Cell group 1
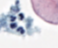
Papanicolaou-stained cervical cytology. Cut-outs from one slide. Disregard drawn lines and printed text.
Seen here: Trichomonas vaginalis (category: organism).
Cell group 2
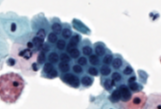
Interpretation: endocervical cell(s).
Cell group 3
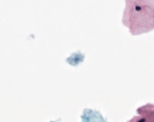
Trichomonas vaginalis. Category: organism.